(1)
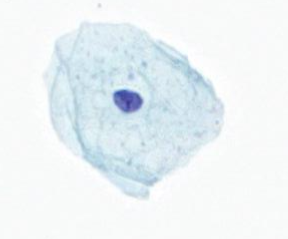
Papanicolaou-stained cervical cytology.
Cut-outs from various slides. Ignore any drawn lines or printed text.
Interpretation: intermediate squamous cell(s).
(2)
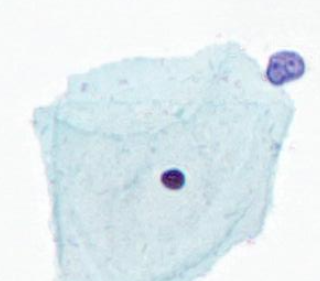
Interpretation: superficial squamous cell(s).
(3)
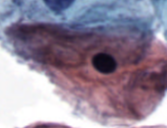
The finding here is superficial squamous cell(s).
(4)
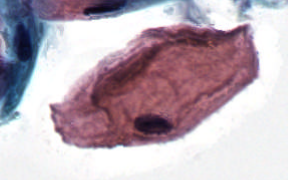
The finding here is superficial squamous cell(s).
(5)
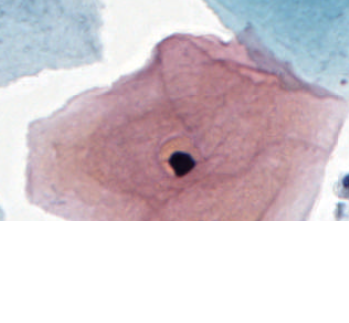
Seen here: superficial squamous cell(s) (category: normal cellular component).
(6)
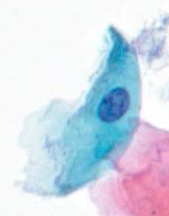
Interpretation: squamous metaplasia.